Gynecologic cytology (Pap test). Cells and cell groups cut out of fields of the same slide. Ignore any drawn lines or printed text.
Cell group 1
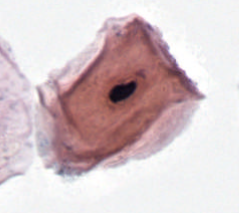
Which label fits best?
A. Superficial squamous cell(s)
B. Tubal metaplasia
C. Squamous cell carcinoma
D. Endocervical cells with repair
A. Superficial squamous cell(s)
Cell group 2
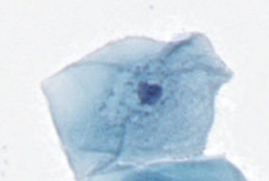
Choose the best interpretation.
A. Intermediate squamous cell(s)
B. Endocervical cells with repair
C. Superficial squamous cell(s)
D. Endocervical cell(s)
C. Superficial squamous cell(s)